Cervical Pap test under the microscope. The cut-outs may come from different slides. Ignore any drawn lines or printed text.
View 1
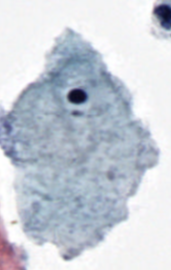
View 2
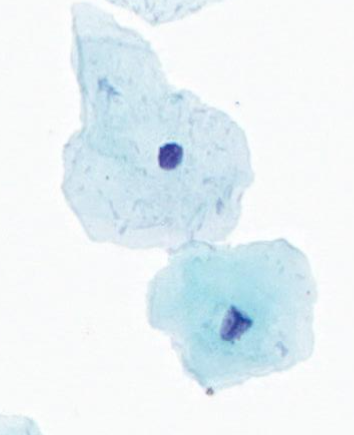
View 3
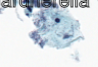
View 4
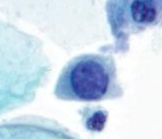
View 1: superficial squamous cell(s)
View 2: intermediate squamous cell(s)
View 3: Gardnerella vaginalis (shift in flora suggestive of bacterial vaginosis)
View 4: atypical squamous cells, cannot exclude HSIL (ASC-H)